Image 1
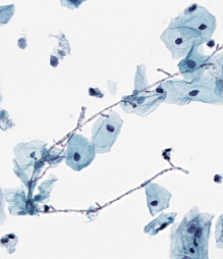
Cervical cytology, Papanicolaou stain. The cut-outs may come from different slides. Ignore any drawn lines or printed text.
Finding: fungal organisms morphologically consistent with Candida spp.
Category: organism
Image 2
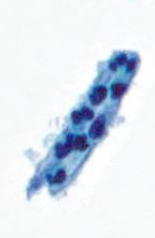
Finding: polymorphonuclear neutrophil(s)
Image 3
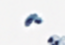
Finding: endocervical glandular cell(s)
Category: normal cellular component
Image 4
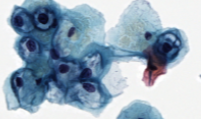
Finding: LSIL
Category: epithelial cell abnormality, squamous